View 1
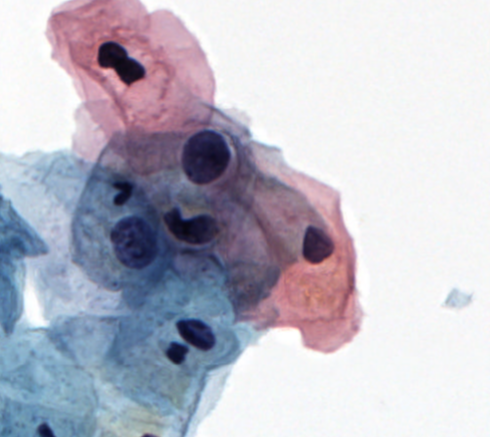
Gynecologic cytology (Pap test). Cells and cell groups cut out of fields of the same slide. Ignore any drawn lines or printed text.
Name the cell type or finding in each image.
Seen here: atypical squamous cells of undetermined significance (ASC-US) (category: epithelial cell abnormality, squamous).
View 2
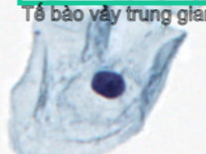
This shows intermediate squamous cell(s).